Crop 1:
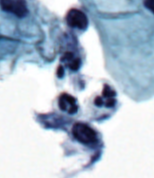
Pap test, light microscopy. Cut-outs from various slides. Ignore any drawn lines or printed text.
Interpretation: polymorphonuclear neutrophil(s).
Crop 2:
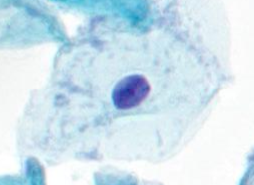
Intermediate squamous cell(s). Category: normal cellular component.
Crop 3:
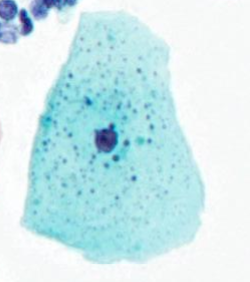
Read as superficial squamous cell(s).
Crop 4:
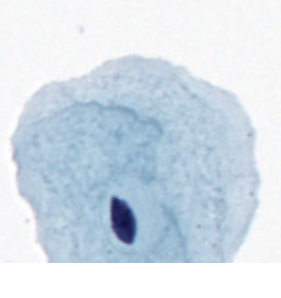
Read as intermediate squamous cell(s).
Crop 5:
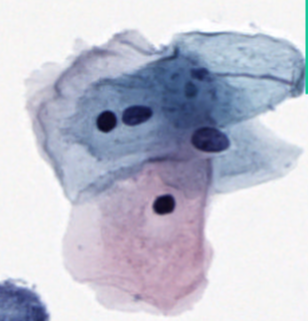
Interpretation: superficial squamous cell(s).